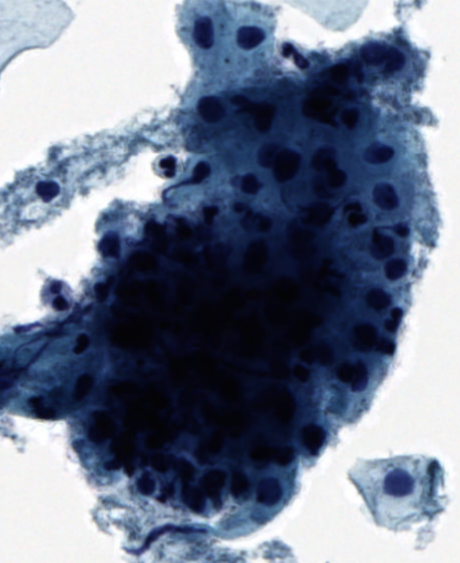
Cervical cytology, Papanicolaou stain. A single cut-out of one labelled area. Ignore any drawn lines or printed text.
Read as parabasal cell(s).